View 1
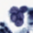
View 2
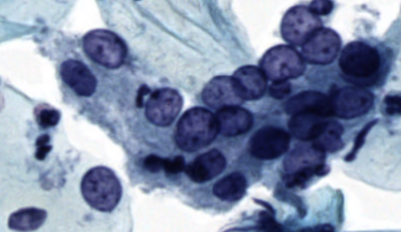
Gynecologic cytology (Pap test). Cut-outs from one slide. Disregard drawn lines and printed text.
{"view_1": "HSIL", "view_2": "HSIL"}